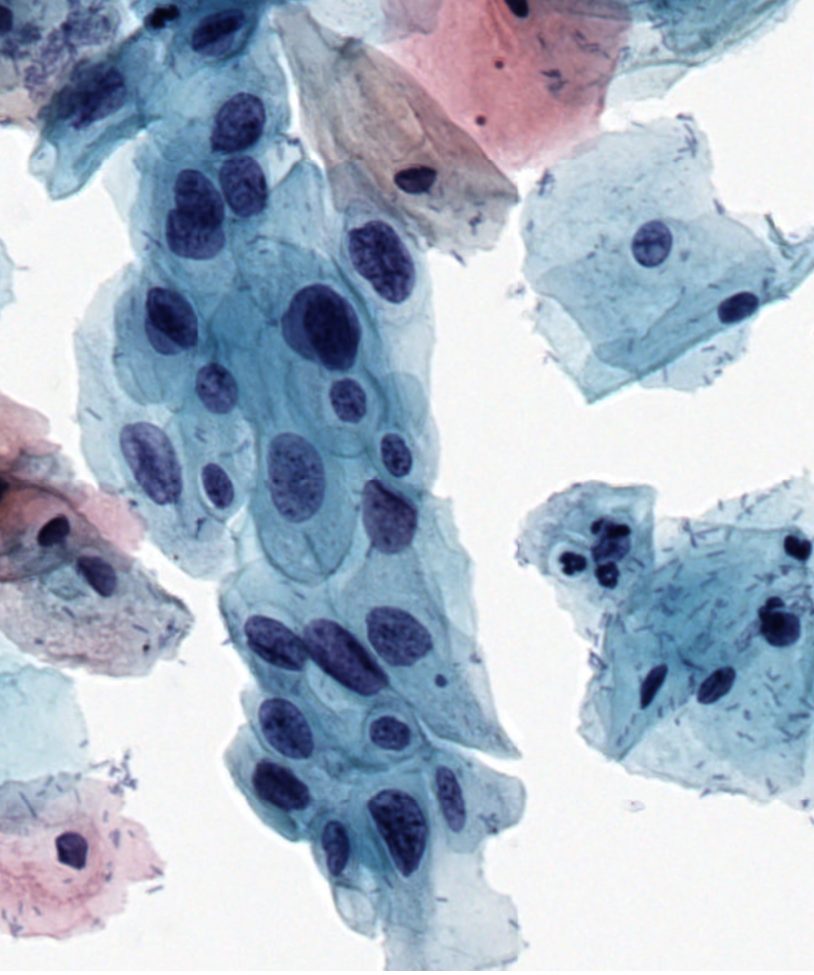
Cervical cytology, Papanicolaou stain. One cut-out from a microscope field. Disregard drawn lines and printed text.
Finding: LSIL
Category: epithelial cell abnormality, squamous